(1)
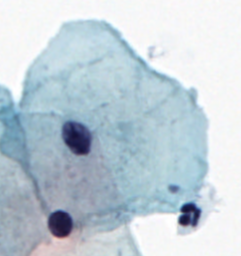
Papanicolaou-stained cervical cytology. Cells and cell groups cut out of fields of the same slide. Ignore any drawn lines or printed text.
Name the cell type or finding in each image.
Read as intermediate squamous cell(s).
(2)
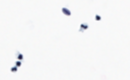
Read as lymphocyte(s).
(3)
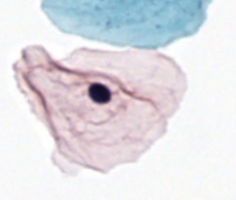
Superficial squamous cell(s). Category: normal cellular component.
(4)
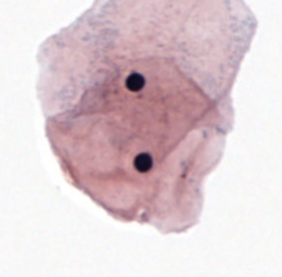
Interpretation: superficial squamous cell(s).